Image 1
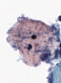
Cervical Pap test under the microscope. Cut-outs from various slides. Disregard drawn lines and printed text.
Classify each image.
The finding here is superficial squamous cell(s).
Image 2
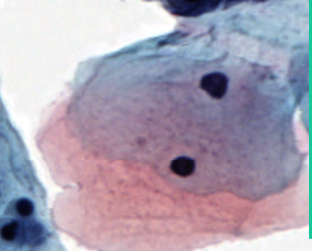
Interpretation: superficial squamous cell(s).
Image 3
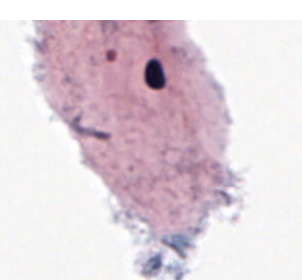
The finding here is superficial squamous cell(s).
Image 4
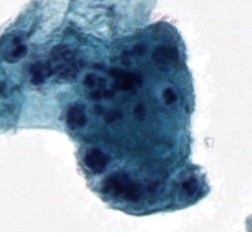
Seen here: high-grade squamous intraepithelial lesion (HSIL) (category: epithelial cell abnormality, squamous).
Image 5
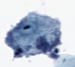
Gardnerella vaginalis (shift in flora suggestive of bacterial vaginosis). Category: organism.
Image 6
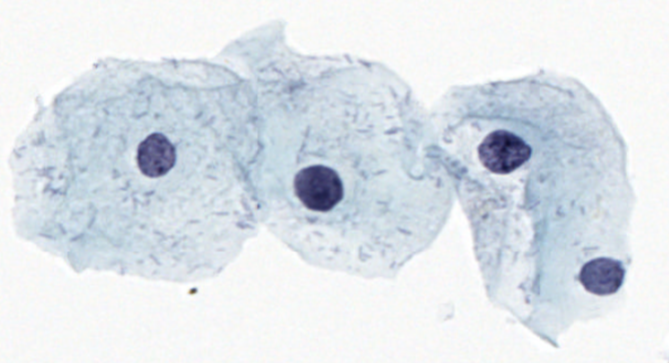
Seen here: intermediate squamous cell(s) (category: normal cellular component).
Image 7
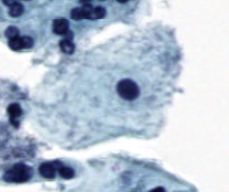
Interpretation: superficial squamous cell(s).
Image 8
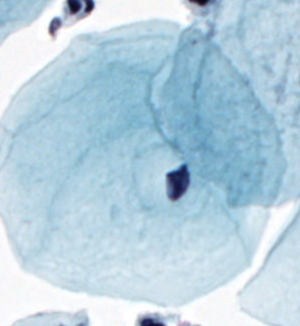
The finding here is superficial squamous cell(s).